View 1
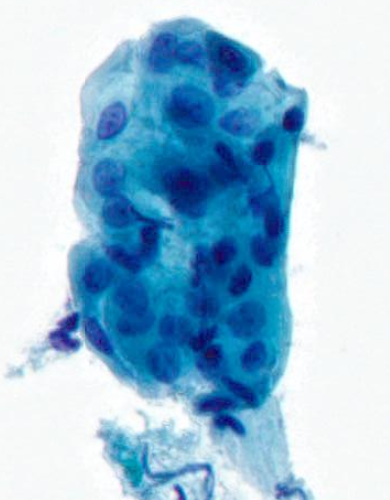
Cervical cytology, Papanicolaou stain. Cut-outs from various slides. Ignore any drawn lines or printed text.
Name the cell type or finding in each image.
Parabasal cell(s). Category: normal cellular component.
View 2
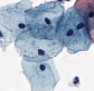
Intermediate squamous cell(s).
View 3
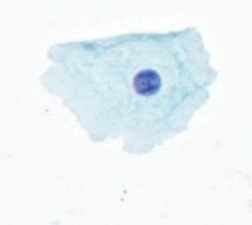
Seen here: intermediate squamous cell(s) (category: normal cellular component).
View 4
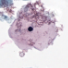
Interpretation: superficial squamous cell(s).